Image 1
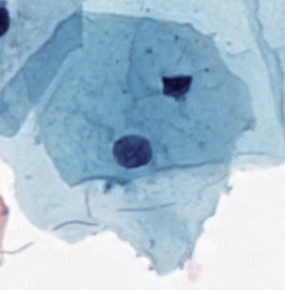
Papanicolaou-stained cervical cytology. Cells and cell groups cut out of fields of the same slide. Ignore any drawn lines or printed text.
Read as intermediate squamous cell(s).
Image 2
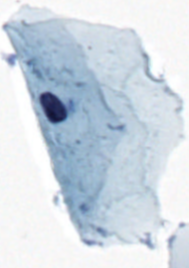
Read as intermediate squamous cell(s).